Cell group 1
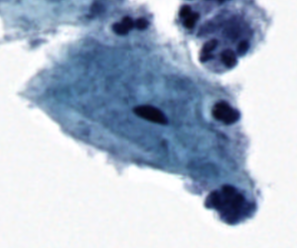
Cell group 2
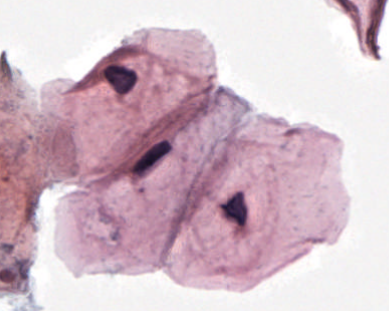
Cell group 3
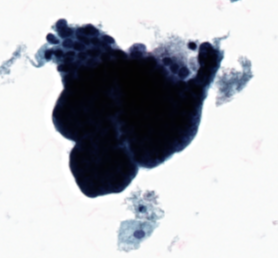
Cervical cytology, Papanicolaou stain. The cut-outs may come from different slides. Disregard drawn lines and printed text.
Cell group 1: superficial squamous cell(s)
Cell group 2: superficial squamous cell(s)
Cell group 3: endometrial cells